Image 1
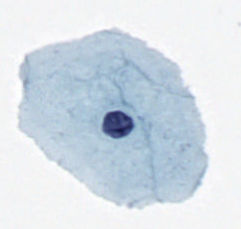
Papanicolaou-stained cervical cytology.
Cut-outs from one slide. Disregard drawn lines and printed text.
Interpretation: intermediate squamous cell(s).
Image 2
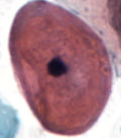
This shows superficial squamous cell(s).